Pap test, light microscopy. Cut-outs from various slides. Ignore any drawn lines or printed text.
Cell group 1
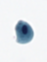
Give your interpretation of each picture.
Squamous metaplasia. Category: non-neoplastic finding.
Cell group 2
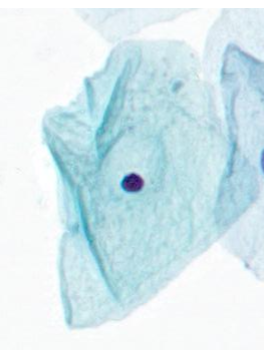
Superficial squamous cell(s). Category: normal cellular component.
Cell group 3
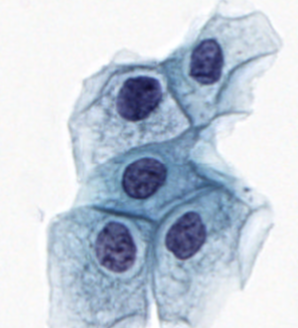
Read as low-grade squamous intraepithelial lesion (LSIL).
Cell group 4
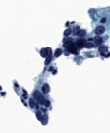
Interpretation: HSIL.
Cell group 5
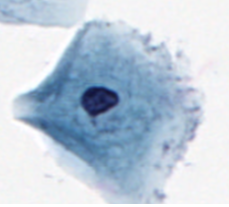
The finding here is intermediate squamous cell(s).